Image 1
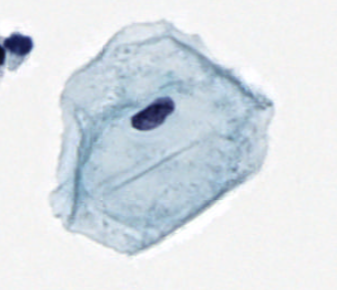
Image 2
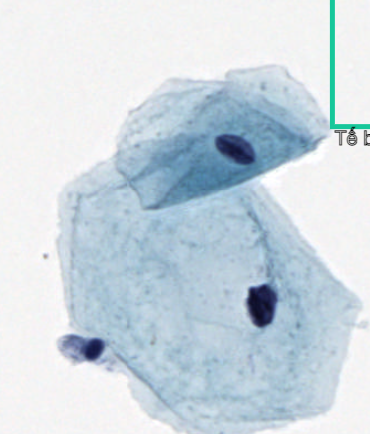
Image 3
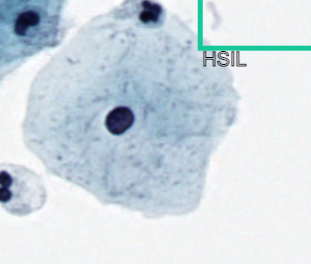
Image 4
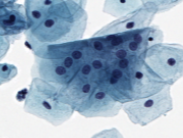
Cervical cytology, Papanicolaou stain.
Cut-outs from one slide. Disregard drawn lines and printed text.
Image 1: intermediate squamous cell(s)
Image 2: intermediate squamous cell(s)
Image 3: intermediate squamous cell(s)
Image 4: atypical squamous cells of undetermined significance (ASC-US)